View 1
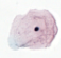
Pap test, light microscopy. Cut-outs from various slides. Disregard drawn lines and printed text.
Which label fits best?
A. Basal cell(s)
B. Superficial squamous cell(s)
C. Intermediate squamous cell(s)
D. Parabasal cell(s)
B. Superficial squamous cell(s)
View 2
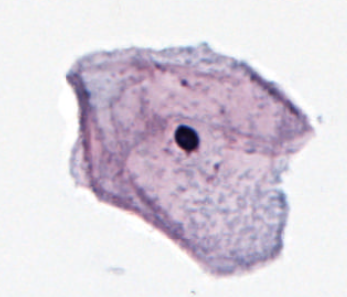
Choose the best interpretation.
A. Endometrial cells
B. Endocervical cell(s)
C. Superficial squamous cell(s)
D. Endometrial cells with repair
C. Superficial squamous cell(s)